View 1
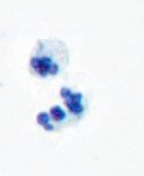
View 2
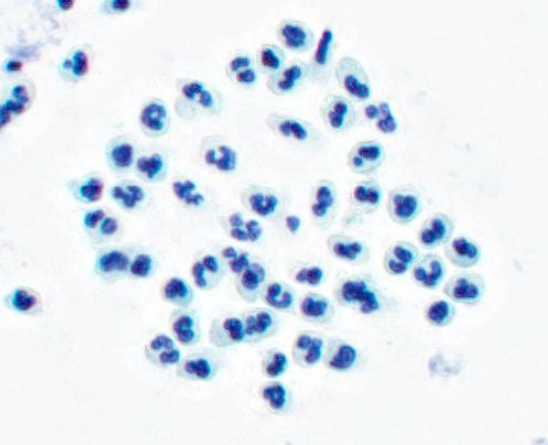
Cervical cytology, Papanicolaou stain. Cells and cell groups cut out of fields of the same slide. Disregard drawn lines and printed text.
View 1: polymorphonuclear neutrophil(s)
View 2: polymorphonuclear neutrophil(s)